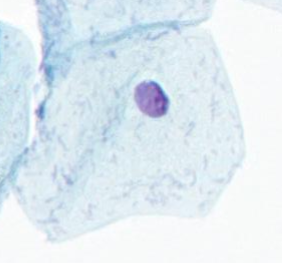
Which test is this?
Cervical Pap test under the microscope.
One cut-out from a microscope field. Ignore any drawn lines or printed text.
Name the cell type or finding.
The finding here is ASC-US.